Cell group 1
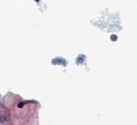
Cervical cytology, Papanicolaou stain.
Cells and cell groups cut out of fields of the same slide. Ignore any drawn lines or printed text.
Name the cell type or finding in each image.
This shows Trichomonas vaginalis.
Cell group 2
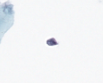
The finding here is Trichomonas vaginalis.
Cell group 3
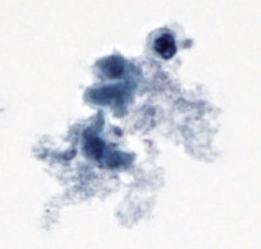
Interpretation: Trichomonas vaginalis.
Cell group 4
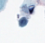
Seen here: Trichomonas vaginalis (category: organism).
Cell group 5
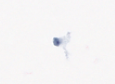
Trichomonas vaginalis.